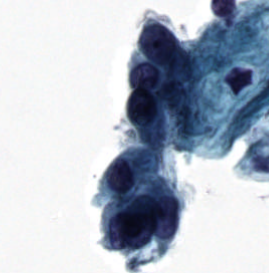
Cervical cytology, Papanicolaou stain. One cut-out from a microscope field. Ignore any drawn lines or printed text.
Read as HSIL.